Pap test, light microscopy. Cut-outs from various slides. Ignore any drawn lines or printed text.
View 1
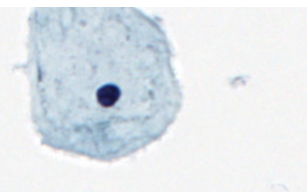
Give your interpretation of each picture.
Interpretation: superficial squamous cell(s).
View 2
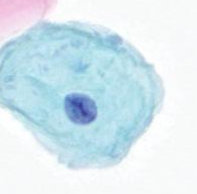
Intermediate squamous cell(s). Category: normal cellular component.
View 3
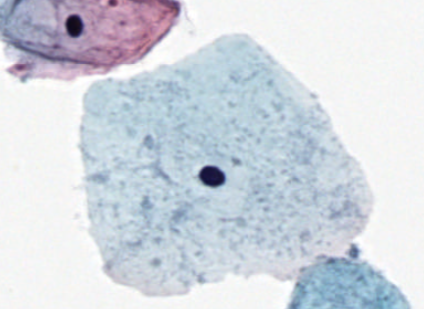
Seen here: superficial squamous cell(s) (category: normal cellular component).
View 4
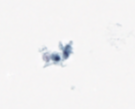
Interpretation: Trichomonas vaginalis.
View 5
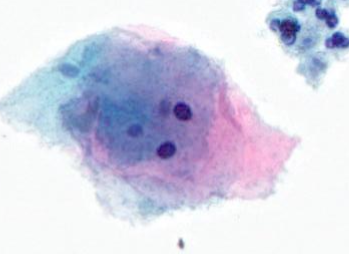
Trichomonas vaginalis. Category: organism.